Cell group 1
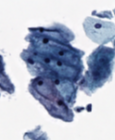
Papanicolaou-stained cervical cytology.
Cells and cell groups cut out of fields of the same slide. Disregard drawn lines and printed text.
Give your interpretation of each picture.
Gardnerella vaginalis.
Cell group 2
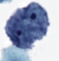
Read as Gardnerella vaginalis.
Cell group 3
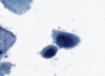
ASC-H.
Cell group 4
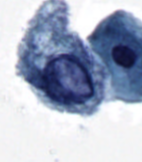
ASC-H.
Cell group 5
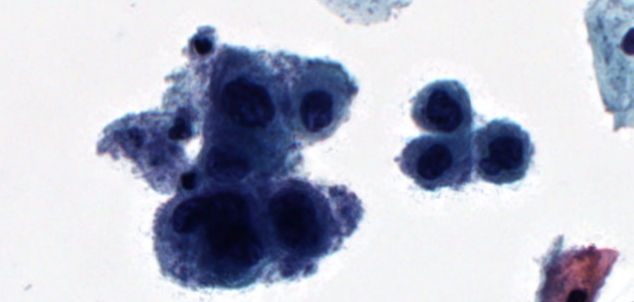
Seen here: ASC-H (category: epithelial cell abnormality, squamous).
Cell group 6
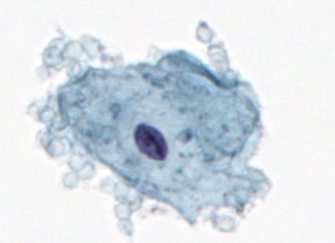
Read as intermediate squamous cell(s).
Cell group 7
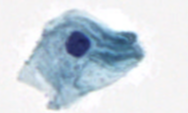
Seen here: intermediate squamous cell(s) (category: normal cellular component).
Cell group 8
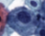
The finding here is LSIL.